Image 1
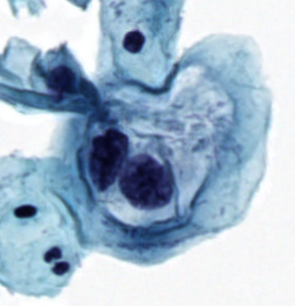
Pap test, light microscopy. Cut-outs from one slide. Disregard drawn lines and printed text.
{"finding": "LSIL", "category": "epithelial cell abnormality, squamous"}
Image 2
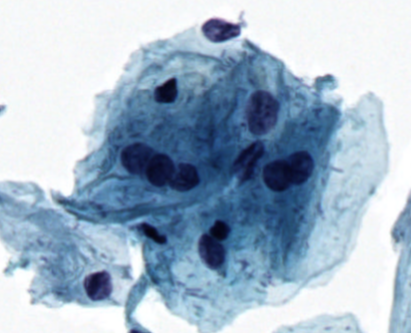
{"finding": "intermediate squamous cell(s)", "category": "normal cellular component"}
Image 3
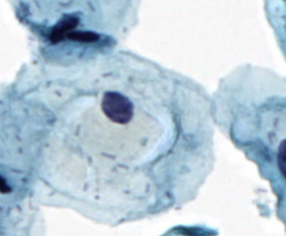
{"finding": "intermediate squamous cell(s)", "category": "normal cellular component"}
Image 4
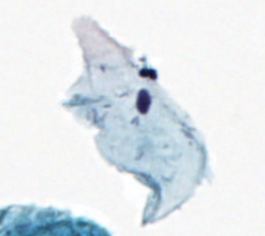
{"finding": "superficial squamous cell(s)", "category": "normal cellular component"}
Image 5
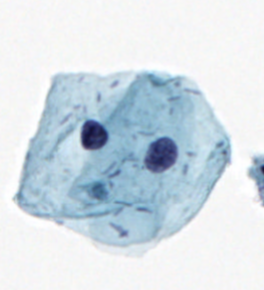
{"finding": "intermediate squamous cell(s)", "category": "normal cellular component"}
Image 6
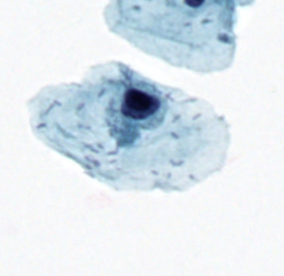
{"finding": "intermediate squamous cell(s)", "category": "normal cellular component"}
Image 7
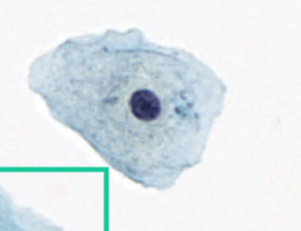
{"finding": "intermediate squamous cell(s)", "category": "normal cellular component"}
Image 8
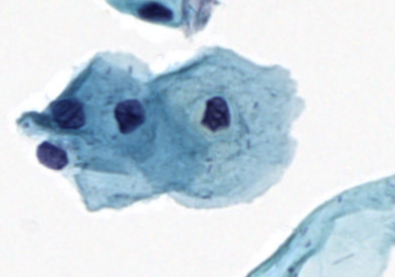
{"finding": "intermediate squamous cell(s)", "category": "normal cellular component"}